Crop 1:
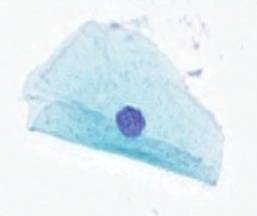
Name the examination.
Cervical Pap test under the microscope.
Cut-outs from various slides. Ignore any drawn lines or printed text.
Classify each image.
Read as intermediate squamous cell(s).
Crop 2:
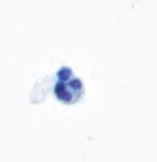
Read as polymorphonuclear neutrophil(s).
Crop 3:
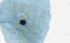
This shows superficial squamous cell(s).
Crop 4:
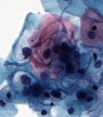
Low-grade squamous intraepithelial lesion (LSIL).
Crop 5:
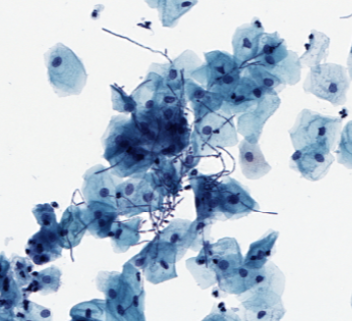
Interpretation: Candida spp.
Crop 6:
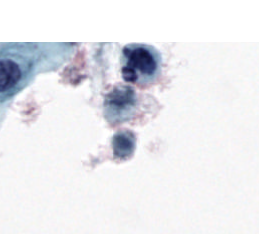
Trichomonas vaginalis.